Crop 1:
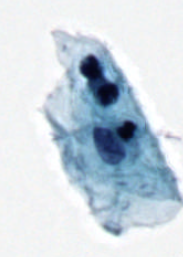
Papanicolaou-stained cervical cytology.
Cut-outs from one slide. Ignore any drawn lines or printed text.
Finding: intermediate squamous cell(s)
Category: normal cellular component
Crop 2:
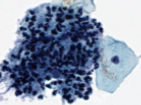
Finding: neutrophil(s)
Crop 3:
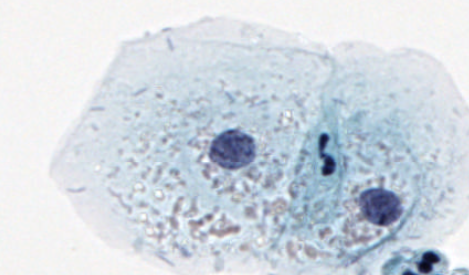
Finding: intermediate squamous cell(s)
Category: normal cellular component
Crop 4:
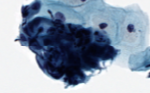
Finding: squamous cell(s) with repair
Category: non-neoplastic finding
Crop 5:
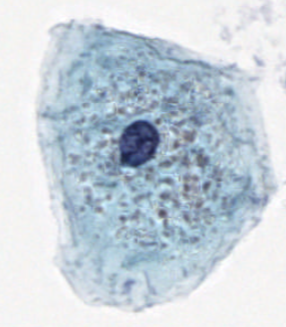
Finding: intermediate squamous cell(s)
Category: normal cellular component